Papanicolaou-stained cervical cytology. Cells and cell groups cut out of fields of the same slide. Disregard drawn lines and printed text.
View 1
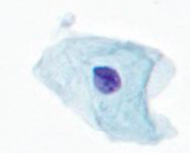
Interpretation: intermediate squamous cell(s).
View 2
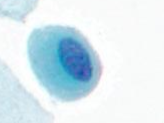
The finding here is squamous metaplasia.
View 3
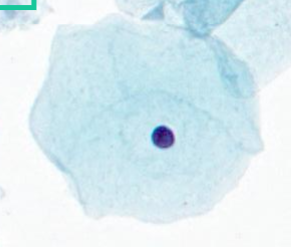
This shows superficial squamous cell(s).
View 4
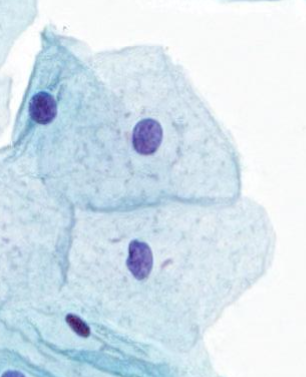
The finding here is intermediate squamous cell(s).